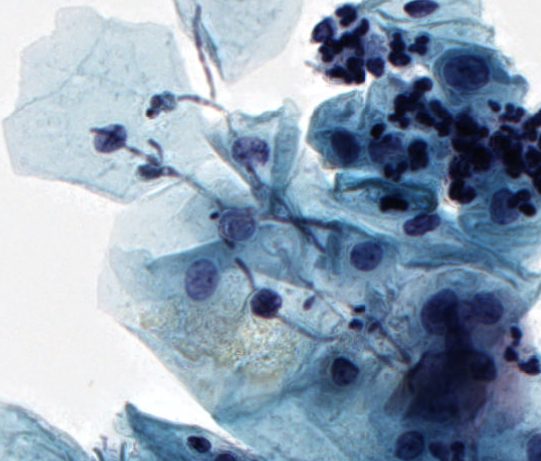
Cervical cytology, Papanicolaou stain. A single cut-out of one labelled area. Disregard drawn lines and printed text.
The finding here is fungal organisms morphologically consistent with Candida spp.